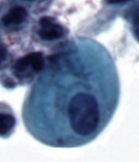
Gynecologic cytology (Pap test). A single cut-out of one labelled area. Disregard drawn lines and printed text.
Squamous metaplasia. Category: non-neoplastic finding.